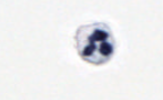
Cervical Pap test under the microscope.
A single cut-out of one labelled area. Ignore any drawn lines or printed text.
Read as polymorphonuclear neutrophil(s).